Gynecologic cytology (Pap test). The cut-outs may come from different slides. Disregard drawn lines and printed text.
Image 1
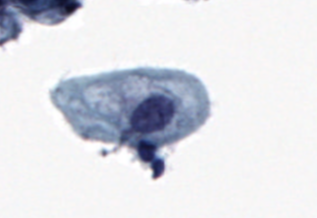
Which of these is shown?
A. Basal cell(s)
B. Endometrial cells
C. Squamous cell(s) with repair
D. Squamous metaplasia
D. Squamous metaplasia
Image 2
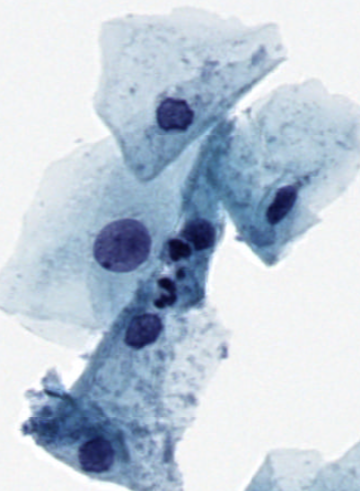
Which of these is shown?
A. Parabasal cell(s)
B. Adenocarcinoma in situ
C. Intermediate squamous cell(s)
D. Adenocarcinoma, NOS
C. Intermediate squamous cell(s)
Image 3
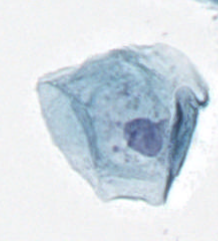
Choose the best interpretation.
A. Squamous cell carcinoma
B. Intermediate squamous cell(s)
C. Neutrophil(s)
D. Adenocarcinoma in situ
B. Intermediate squamous cell(s)